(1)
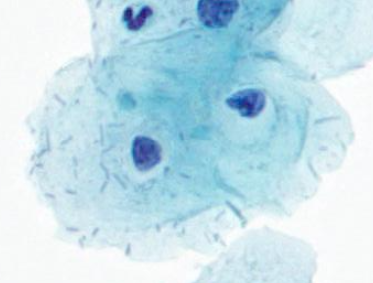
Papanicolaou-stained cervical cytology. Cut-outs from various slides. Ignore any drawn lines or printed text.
This shows superficial squamous cell(s).
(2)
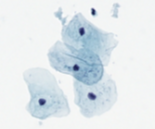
This shows superficial squamous cell(s).